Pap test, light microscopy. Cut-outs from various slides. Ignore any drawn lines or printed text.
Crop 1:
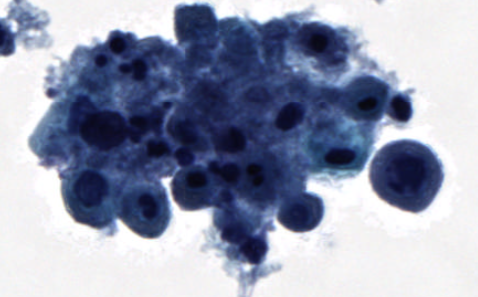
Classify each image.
Interpretation: parabasal cell(s).
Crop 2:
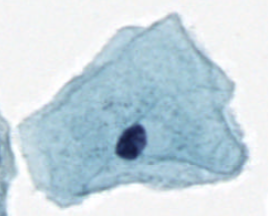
Seen here: intermediate squamous cell(s) (category: normal cellular component).
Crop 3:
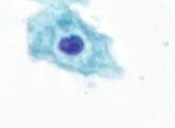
Squamous cell(s) with a perinuclear halo.
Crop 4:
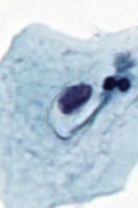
The finding here is intermediate squamous cell(s).
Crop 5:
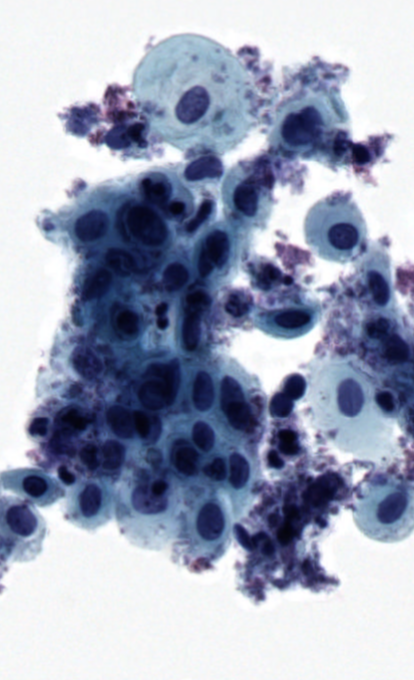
Interpretation: HSIL.